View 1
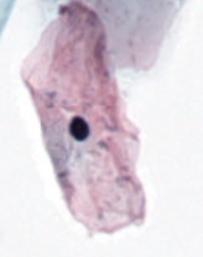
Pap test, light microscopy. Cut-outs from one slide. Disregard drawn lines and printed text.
Finding: superficial squamous cell(s)
Category: normal cellular component
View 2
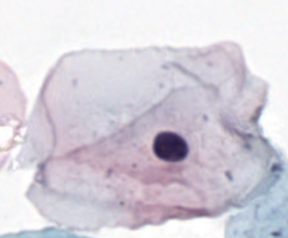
Finding: superficial squamous cell(s)
Category: normal cellular component
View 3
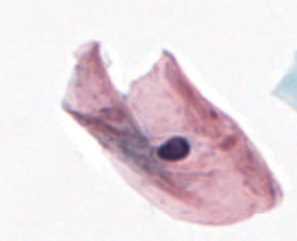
Finding: superficial squamous cell(s)
Category: normal cellular component
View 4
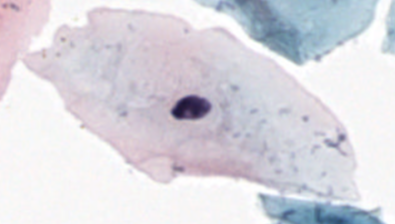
Finding: superficial squamous cell(s)
Category: normal cellular component
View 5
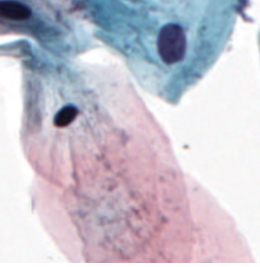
Finding: superficial squamous cell(s)
Category: normal cellular component
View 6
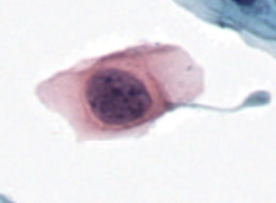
Finding: low-grade squamous intraepithelial lesion (LSIL)
Category: epithelial cell abnormality, squamous
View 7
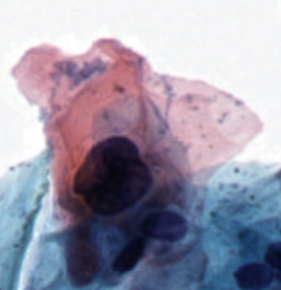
Finding: low-grade squamous intraepithelial lesion (LSIL)
Category: epithelial cell abnormality, squamous
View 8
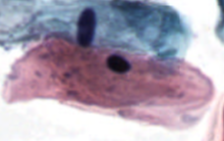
Finding: superficial squamous cell(s)
Category: normal cellular component